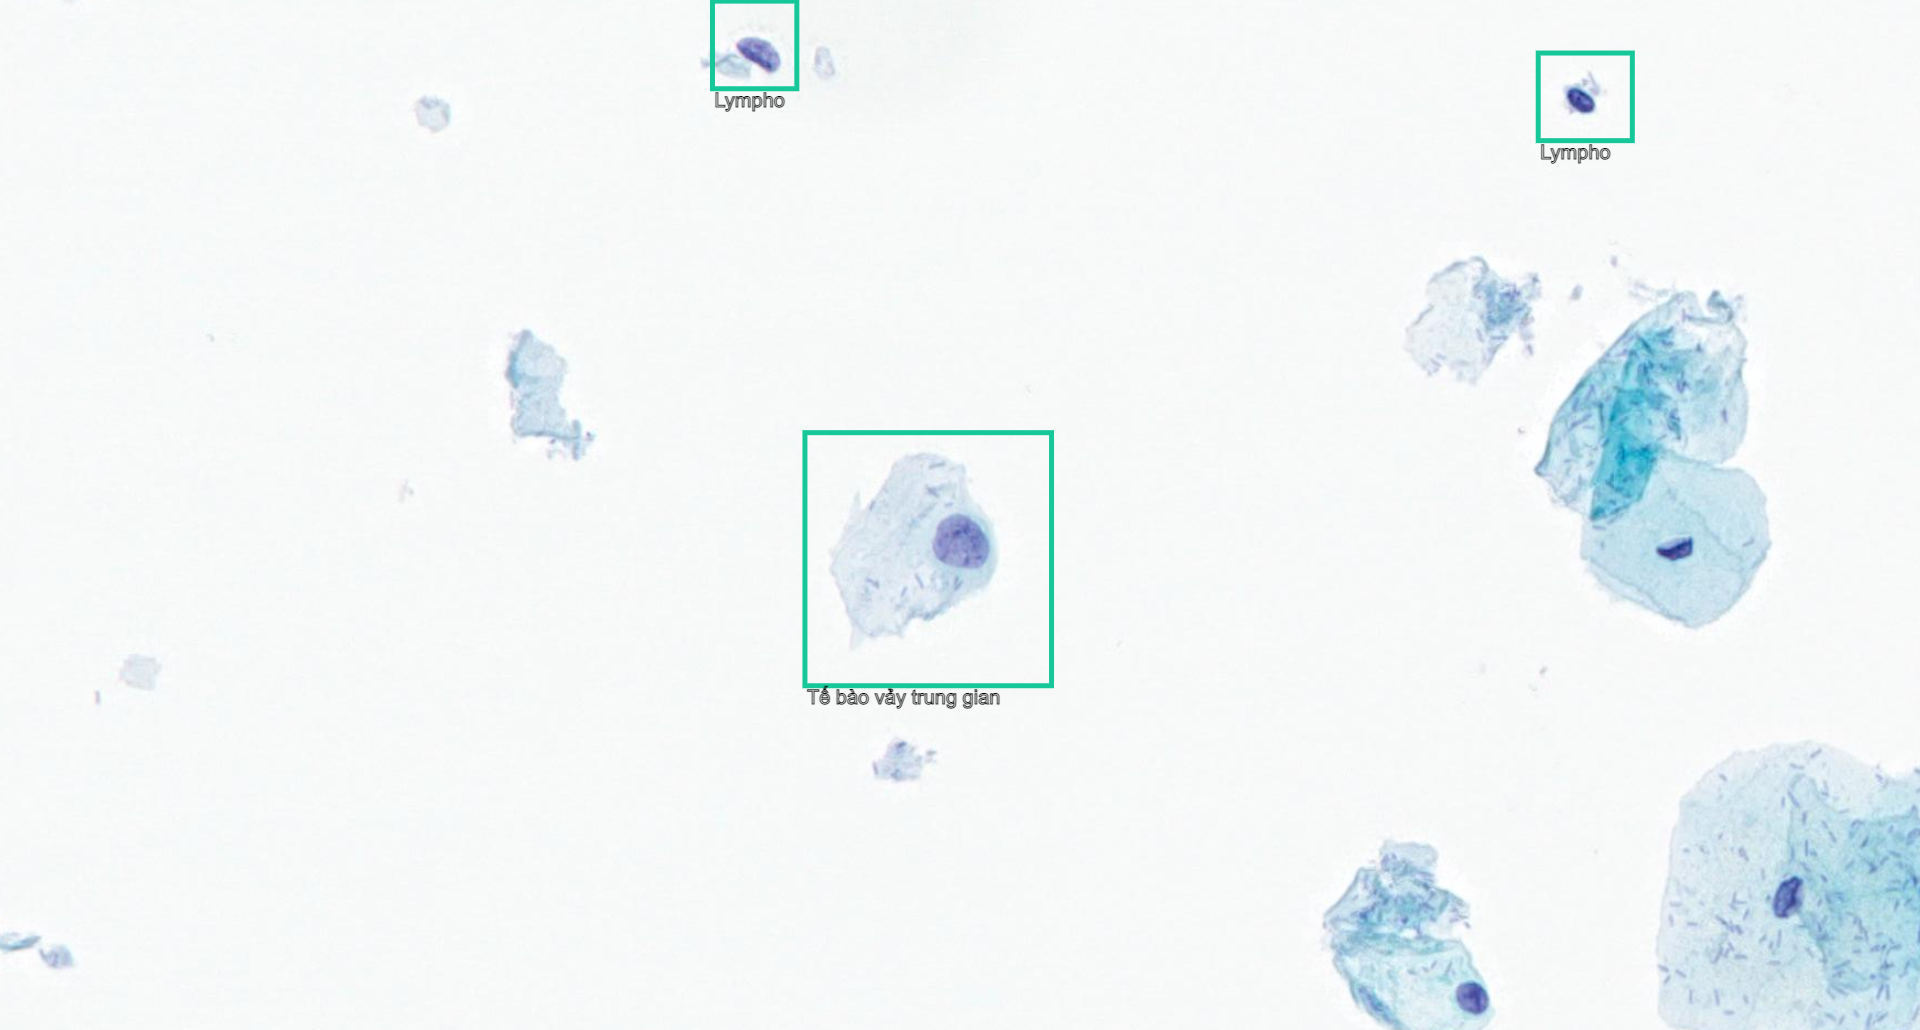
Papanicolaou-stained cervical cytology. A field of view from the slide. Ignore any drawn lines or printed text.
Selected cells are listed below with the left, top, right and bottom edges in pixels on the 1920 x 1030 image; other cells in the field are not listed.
- left=712, top=1, right=797, bottom=89: lymphocyte(s)
- left=805, top=433, right=1052, bottom=686: atypical squamous cells of undetermined significance (ASC-US)
- left=1538, top=53, right=1632, bottom=141: lymphocyte(s)
- left=1576, top=368, right=1799, bottom=674: superficial squamous cell(s)